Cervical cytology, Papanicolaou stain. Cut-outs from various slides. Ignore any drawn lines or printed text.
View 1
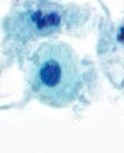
Finding: parabasal cell(s)
Category: normal cellular component
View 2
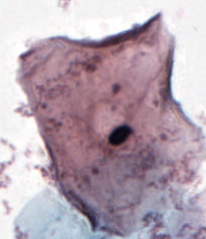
Finding: superficial squamous cell(s)
Category: normal cellular component
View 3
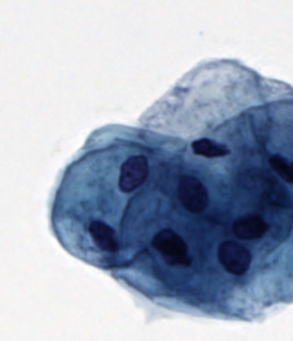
Finding: intermediate squamous cell(s)
Category: normal cellular component
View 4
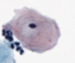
Finding: superficial squamous cell(s)
Category: normal cellular component
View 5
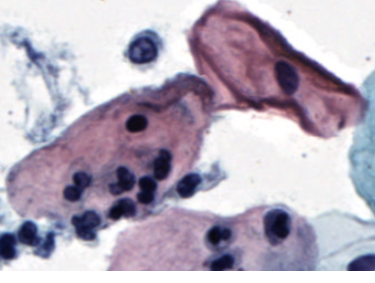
Finding: superficial squamous cell(s)
Category: normal cellular component
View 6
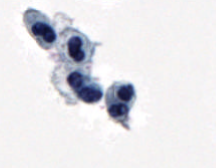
Finding: polymorphonuclear neutrophil(s)